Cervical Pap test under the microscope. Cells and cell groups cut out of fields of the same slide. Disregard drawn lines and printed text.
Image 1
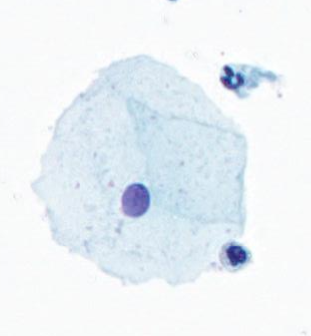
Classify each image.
Seen here: intermediate squamous cell(s) (category: normal cellular component).
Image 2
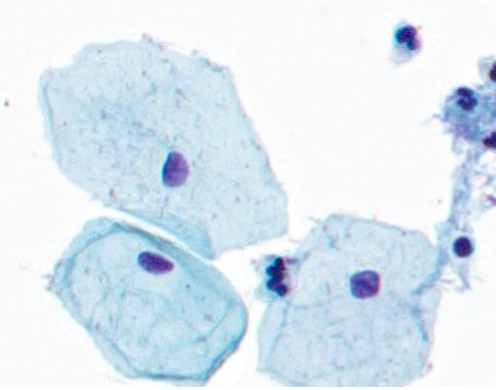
Intermediate squamous cell(s). Category: normal cellular component.
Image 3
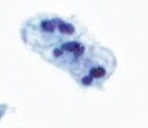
Interpretation: polymorphonuclear neutrophil(s).
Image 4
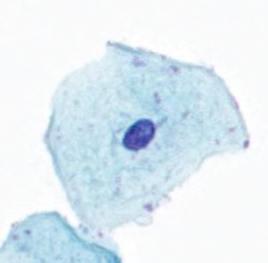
Seen here: intermediate squamous cell(s) (category: normal cellular component).
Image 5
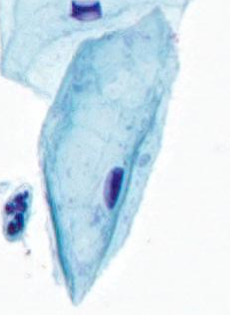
The finding here is superficial squamous cell(s).